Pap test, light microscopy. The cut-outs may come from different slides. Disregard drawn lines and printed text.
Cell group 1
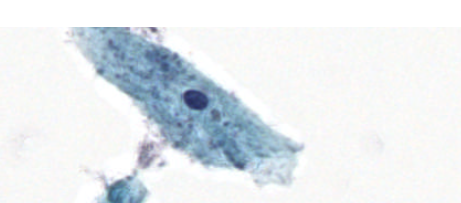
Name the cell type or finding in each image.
Gardnerella vaginalis (shift in flora suggestive of bacterial vaginosis). Category: organism.
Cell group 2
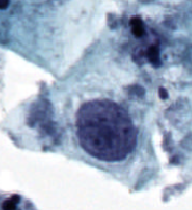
ASC-US.
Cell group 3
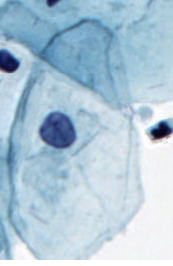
Interpretation: intermediate squamous cell(s).
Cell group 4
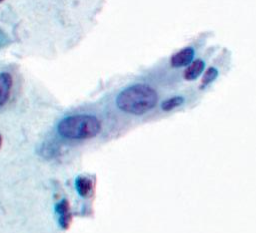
The finding here is endocervical cells with repair.
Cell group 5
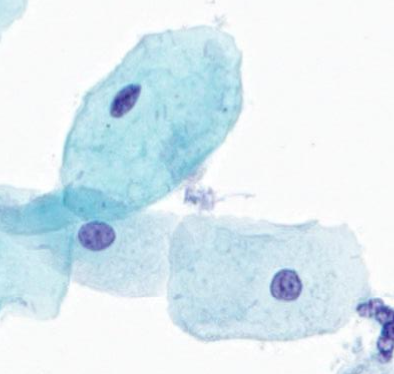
Read as intermediate squamous cell(s).